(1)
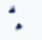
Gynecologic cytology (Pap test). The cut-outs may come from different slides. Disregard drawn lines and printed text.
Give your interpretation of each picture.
This shows polymorphonuclear neutrophil(s).
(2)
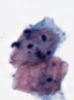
Read as superficial squamous cell(s).
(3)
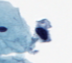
Seen here: atypical squamous cells, cannot exclude HSIL (ASC-H) (category: epithelial cell abnormality, squamous).
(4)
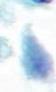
Trichomonas vaginalis. Category: organism.
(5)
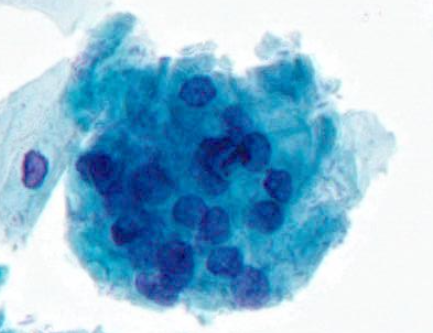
Read as squamous cell(s) with repair.